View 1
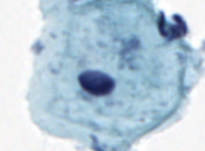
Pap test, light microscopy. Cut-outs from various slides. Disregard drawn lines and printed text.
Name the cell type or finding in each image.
Intermediate squamous cell(s). Category: normal cellular component.
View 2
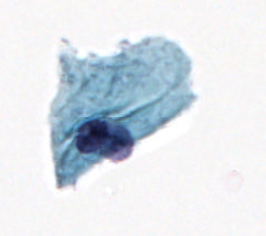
Read as intermediate squamous cell(s).
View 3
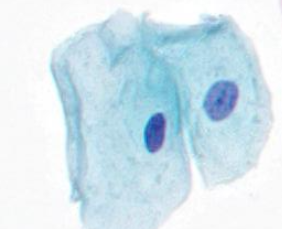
ASC-US.
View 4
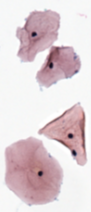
This shows superficial squamous cell(s).
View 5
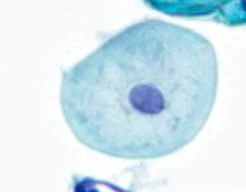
Read as intermediate squamous cell(s).
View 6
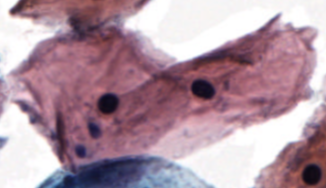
Seen here: superficial squamous cell(s) (category: normal cellular component).
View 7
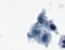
Trichomonas vaginalis.
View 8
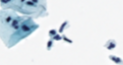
This shows endocervical glandular cell(s).